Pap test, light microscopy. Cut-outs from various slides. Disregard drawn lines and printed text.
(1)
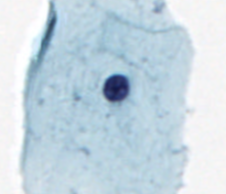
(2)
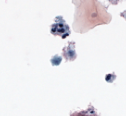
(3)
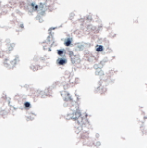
Image 1: superficial squamous cell(s)
Image 2: Trichomonas vaginalis
Image 3: Candida spp.